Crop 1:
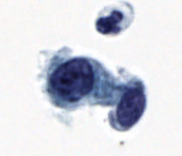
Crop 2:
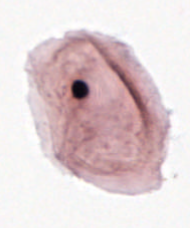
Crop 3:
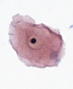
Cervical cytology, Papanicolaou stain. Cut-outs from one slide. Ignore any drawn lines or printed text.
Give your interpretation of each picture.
Crop 1: high-grade squamous intraepithelial lesion (HSIL)
Crop 2: superficial squamous cell(s)
Crop 3: superficial squamous cell(s)